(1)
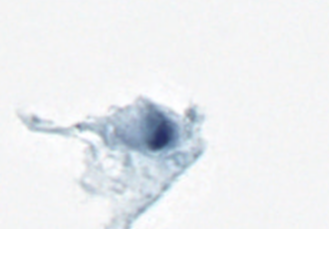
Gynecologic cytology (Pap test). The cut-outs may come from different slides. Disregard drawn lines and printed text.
Read as Trichomonas vaginalis.
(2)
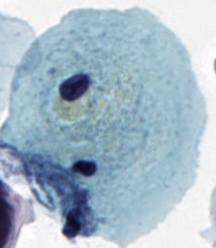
Seen here: intermediate squamous cell(s) (category: normal cellular component).
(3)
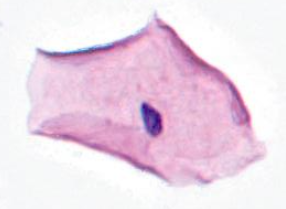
The finding here is superficial squamous cell(s).
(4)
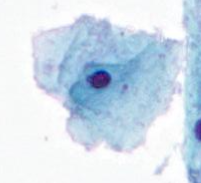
Superficial squamous cell(s). Category: normal cellular component.
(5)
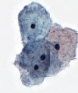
Read as shift in flora suggestive of bacterial vaginosis.